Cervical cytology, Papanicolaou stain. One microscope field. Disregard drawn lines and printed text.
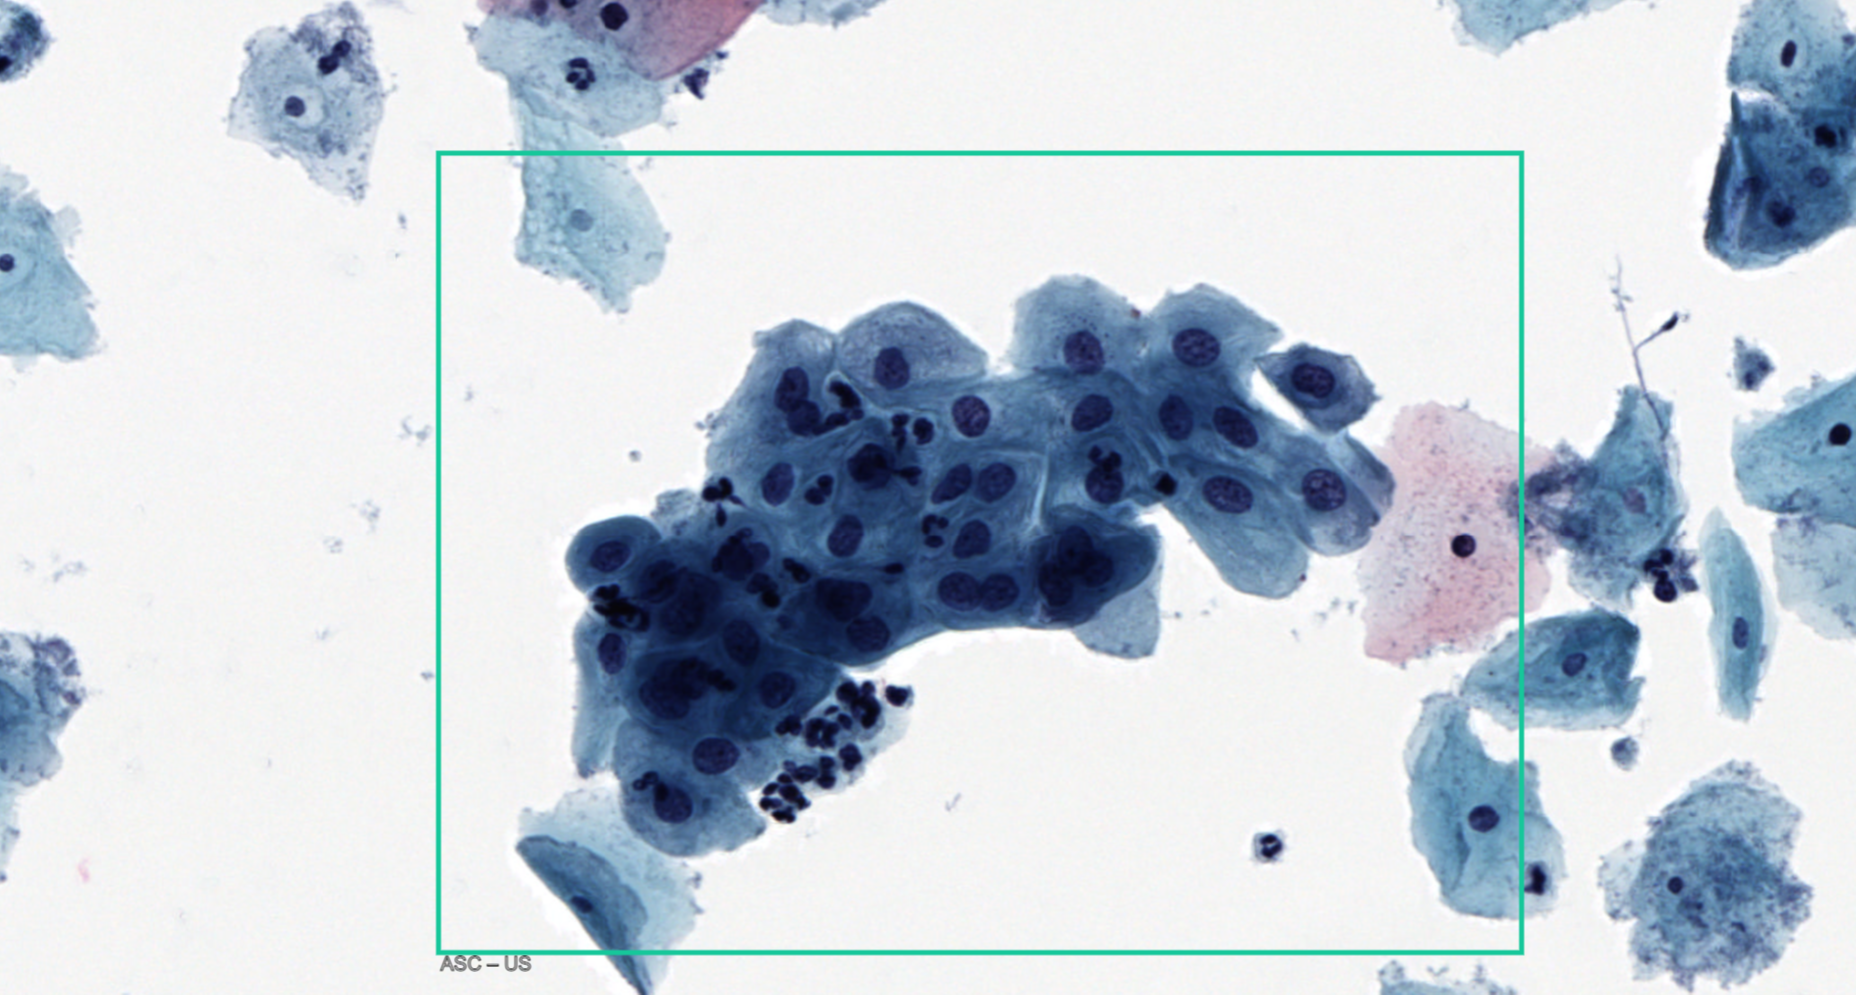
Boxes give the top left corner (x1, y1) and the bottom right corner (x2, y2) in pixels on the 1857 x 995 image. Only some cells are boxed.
- x1=1579, y1=733, x2=1845, y2=995: Gardnerella vaginalis